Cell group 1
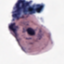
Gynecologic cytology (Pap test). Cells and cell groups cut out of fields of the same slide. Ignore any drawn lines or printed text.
Superficial squamous cell(s). Category: normal cellular component.
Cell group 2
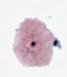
Interpretation: superficial squamous cell(s).
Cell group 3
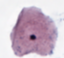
Superficial squamous cell(s).
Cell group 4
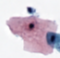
Read as superficial squamous cell(s).